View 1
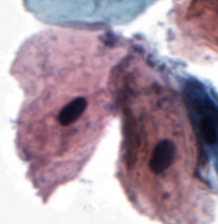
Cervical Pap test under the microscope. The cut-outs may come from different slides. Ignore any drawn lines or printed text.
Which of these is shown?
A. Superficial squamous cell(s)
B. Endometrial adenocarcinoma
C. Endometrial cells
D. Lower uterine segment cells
A. Superficial squamous cell(s)
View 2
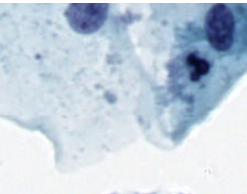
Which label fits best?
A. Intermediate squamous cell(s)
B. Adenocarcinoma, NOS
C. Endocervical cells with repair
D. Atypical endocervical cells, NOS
A. Intermediate squamous cell(s)